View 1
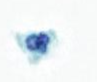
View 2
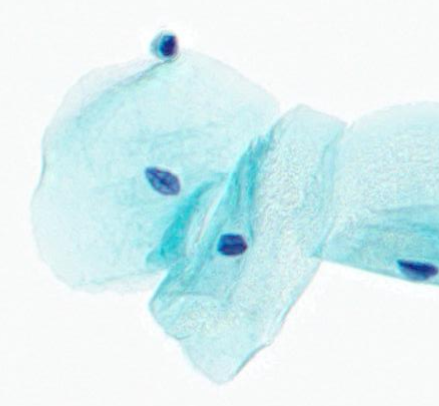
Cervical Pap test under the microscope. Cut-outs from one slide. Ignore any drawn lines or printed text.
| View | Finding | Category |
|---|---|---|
| 1 | neutrophil(s) | - |
| 2 | intermediate squamous cell(s) | normal cellular component |